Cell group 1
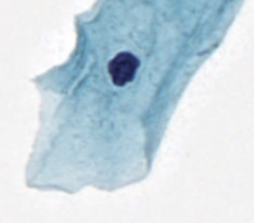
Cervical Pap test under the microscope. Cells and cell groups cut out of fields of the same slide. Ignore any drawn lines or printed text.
Intermediate squamous cell(s).
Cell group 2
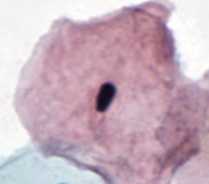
Superficial squamous cell(s). Category: normal cellular component.
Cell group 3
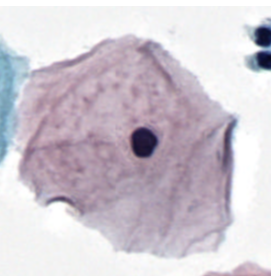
The finding here is superficial squamous cell(s).
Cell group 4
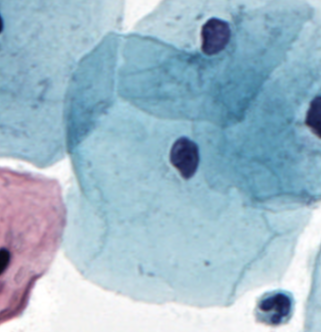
The finding here is intermediate squamous cell(s).
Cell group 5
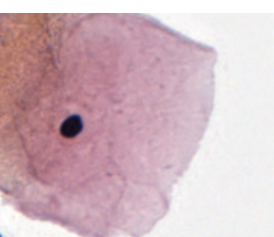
Read as superficial squamous cell(s).
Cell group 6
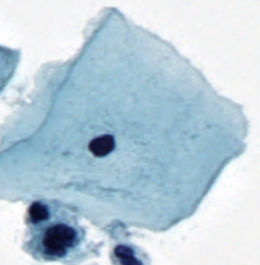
Superficial squamous cell(s). Category: normal cellular component.